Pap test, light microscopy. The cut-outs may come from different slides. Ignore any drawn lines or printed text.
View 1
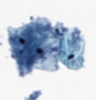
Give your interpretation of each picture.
This shows Gardnerella vaginalis (shift in flora suggestive of bacterial vaginosis).
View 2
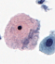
Superficial squamous cell(s).
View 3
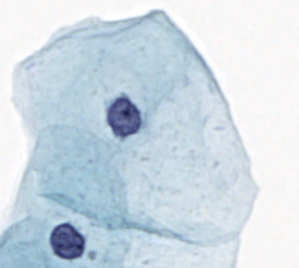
Interpretation: intermediate squamous cell(s).
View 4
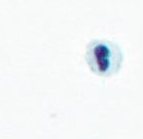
The finding here is neutrophil(s).